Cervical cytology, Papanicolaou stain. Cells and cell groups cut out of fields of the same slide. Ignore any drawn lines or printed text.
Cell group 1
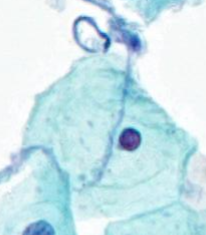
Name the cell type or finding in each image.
The finding here is superficial squamous cell(s).
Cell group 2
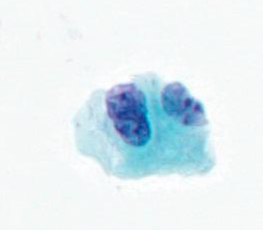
Interpretation: LSIL.
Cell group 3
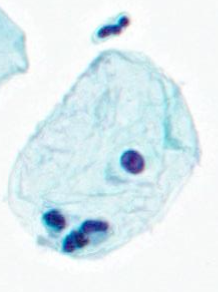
This shows superficial squamous cell(s).
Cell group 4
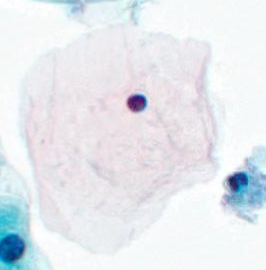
The finding here is superficial squamous cell(s).
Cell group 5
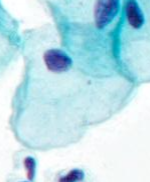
Interpretation: atypical squamous cells of undetermined significance (ASC-US).